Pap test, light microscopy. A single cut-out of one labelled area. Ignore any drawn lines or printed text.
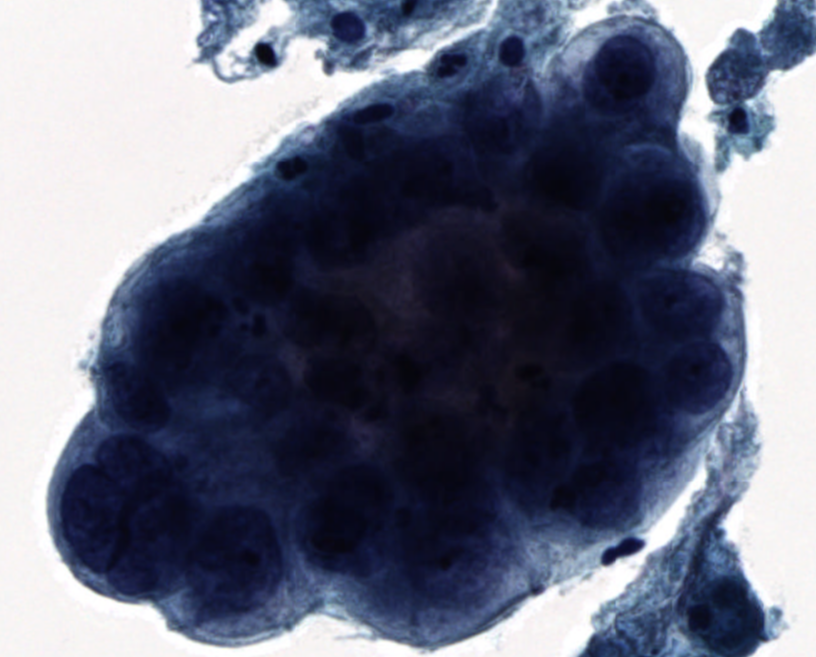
{"finding": "atypical glandular cells, favor neoplastic", "category": "epithelial cell abnormality, glandular"}